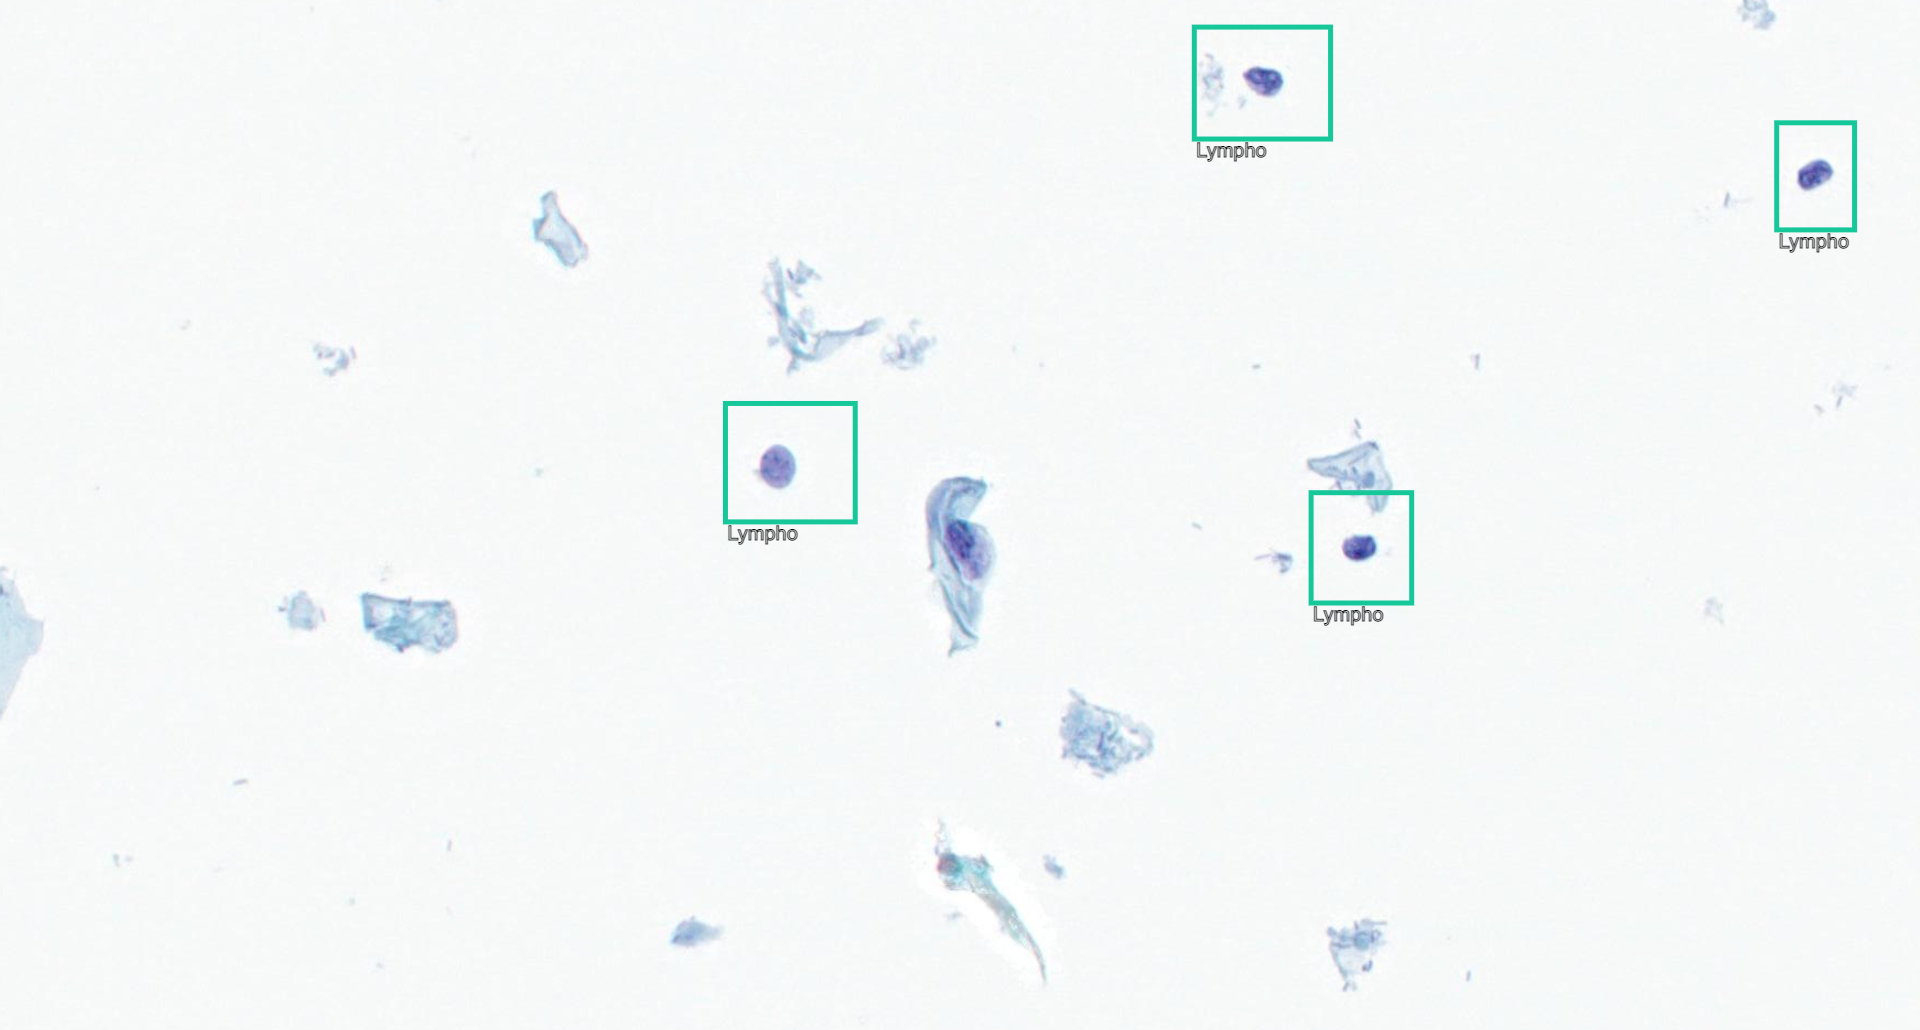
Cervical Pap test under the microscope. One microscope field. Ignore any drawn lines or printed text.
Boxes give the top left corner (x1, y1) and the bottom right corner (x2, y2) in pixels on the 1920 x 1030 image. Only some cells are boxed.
- x1=725, y1=403, x2=855, y2=522: lymphocyte(s)